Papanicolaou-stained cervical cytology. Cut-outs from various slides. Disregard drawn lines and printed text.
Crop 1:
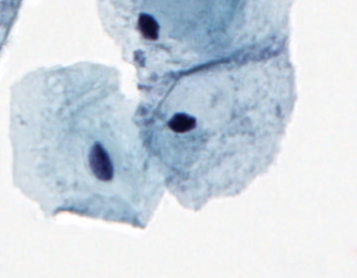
{"finding": "superficial squamous cell(s)", "category": "normal cellular component"}
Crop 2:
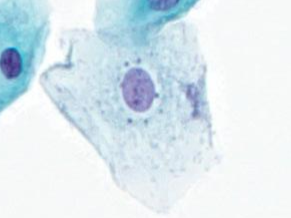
{"finding": "intermediate squamous cell(s)", "category": "normal cellular component"}
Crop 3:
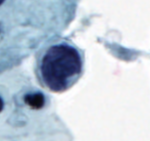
{"finding": "HSIL", "category": "epithelial cell abnormality, squamous"}
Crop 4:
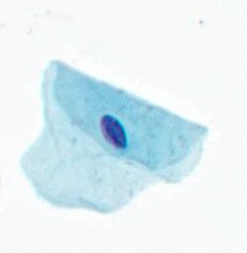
{"finding": "intermediate squamous cell(s)", "category": "normal cellular component"}
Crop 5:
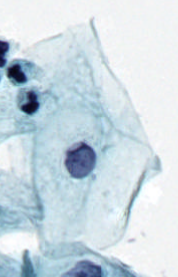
{"finding": "intermediate squamous cell(s)", "category": "normal cellular component"}
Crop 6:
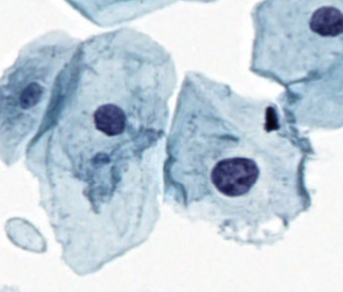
{"finding": "intermediate squamous cell(s)", "category": "normal cellular component"}